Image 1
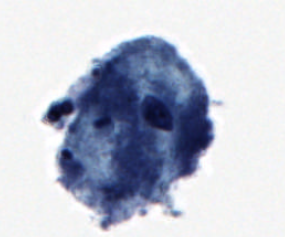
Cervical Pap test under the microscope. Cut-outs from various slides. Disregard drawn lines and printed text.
Read as Gardnerella vaginalis.
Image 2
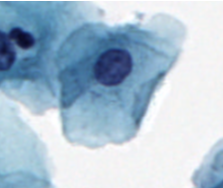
Read as intermediate squamous cell(s).
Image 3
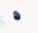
Interpretation: polymorphonuclear neutrophil(s).
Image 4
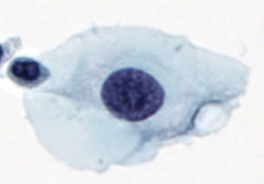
This shows LSIL.
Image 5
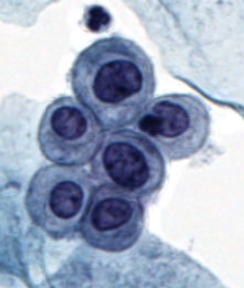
Atypical squamous cells, cannot exclude HSIL (ASC-H). Category: epithelial cell abnormality, squamous.